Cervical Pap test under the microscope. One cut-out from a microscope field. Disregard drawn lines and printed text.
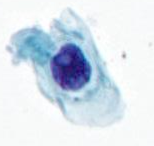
Finding: low-grade squamous intraepithelial lesion (LSIL)
Category: epithelial cell abnormality, squamous